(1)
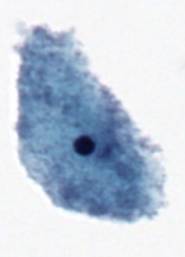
Gynecologic cytology (Pap test).
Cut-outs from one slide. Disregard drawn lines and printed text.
Finding: Gardnerella vaginalis (shift in flora suggestive of bacterial vaginosis)
Category: organism
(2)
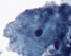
Finding: Gardnerella vaginalis (shift in flora suggestive of bacterial vaginosis)
Category: organism
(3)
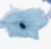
Finding: intermediate squamous cell(s)
Category: normal cellular component
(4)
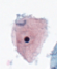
Finding: superficial squamous cell(s)
Category: normal cellular component
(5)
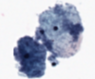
Finding: Gardnerella vaginalis (shift in flora suggestive of bacterial vaginosis)
Category: organism